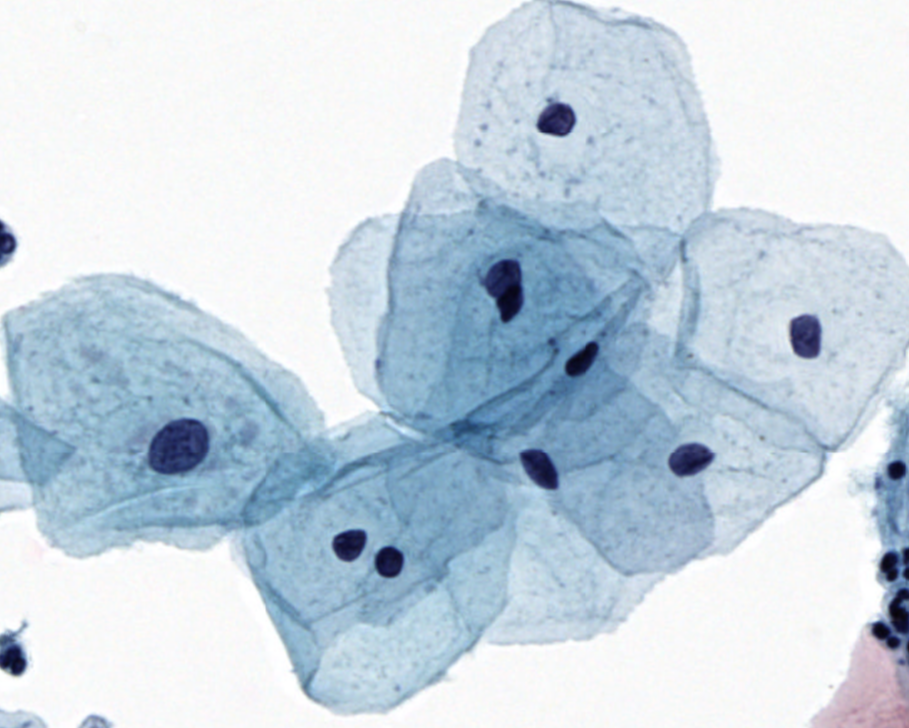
Papanicolaou-stained cervical cytology.
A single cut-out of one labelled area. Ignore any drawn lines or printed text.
Seen here: intermediate squamous cell(s) (category: normal cellular component).